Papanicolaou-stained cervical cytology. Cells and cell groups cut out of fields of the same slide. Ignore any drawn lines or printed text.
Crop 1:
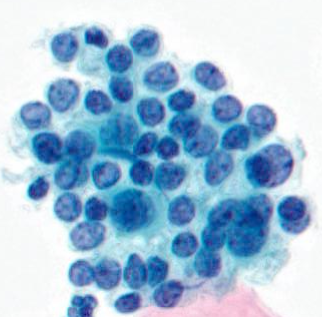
Interpretation: high-grade squamous intraepithelial lesion (HSIL).
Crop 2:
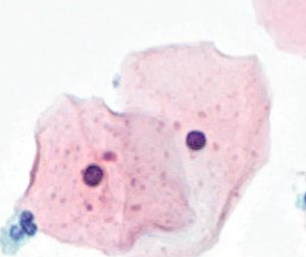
The finding here is superficial squamous cell(s).
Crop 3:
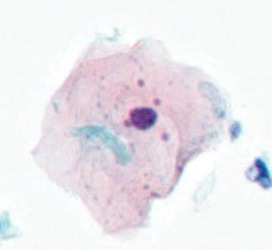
Seen here: superficial squamous cell(s) (category: normal cellular component).
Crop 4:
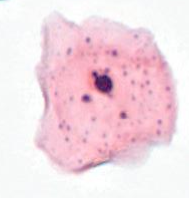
Read as superficial squamous cell(s).
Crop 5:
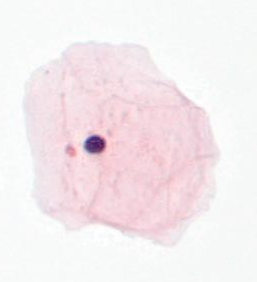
Interpretation: superficial squamous cell(s).